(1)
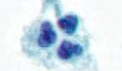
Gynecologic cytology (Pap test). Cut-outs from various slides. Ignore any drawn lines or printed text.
Polymorphonuclear neutrophil(s).
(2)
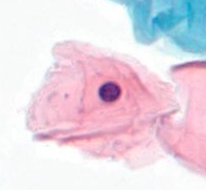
Superficial squamous cell(s).
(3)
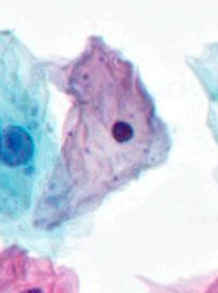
Read as atypical squamous cells of undetermined significance (ASC-US).
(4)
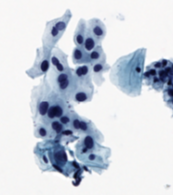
The finding here is HSIL.
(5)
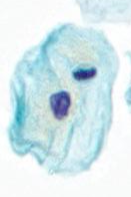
Interpretation: intermediate squamous cell(s).